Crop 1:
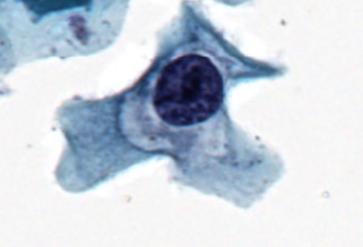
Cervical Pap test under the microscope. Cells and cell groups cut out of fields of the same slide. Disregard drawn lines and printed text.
Finding: low-grade squamous intraepithelial lesion (LSIL)
Category: epithelial cell abnormality, squamous
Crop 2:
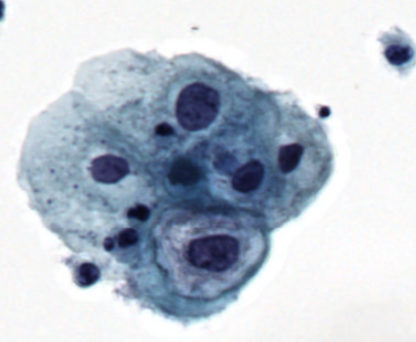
Finding: low-grade squamous intraepithelial lesion (LSIL)
Category: epithelial cell abnormality, squamous
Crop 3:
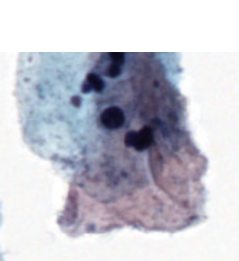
Finding: superficial squamous cell(s)
Category: normal cellular component
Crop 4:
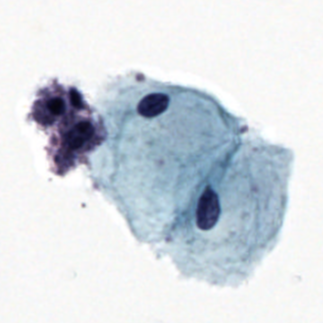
Finding: intermediate squamous cell(s)
Category: normal cellular component
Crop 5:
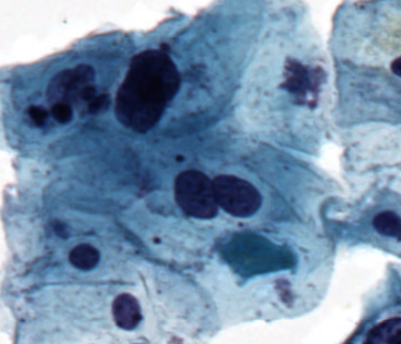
Finding: low-grade squamous intraepithelial lesion (LSIL)
Category: epithelial cell abnormality, squamous